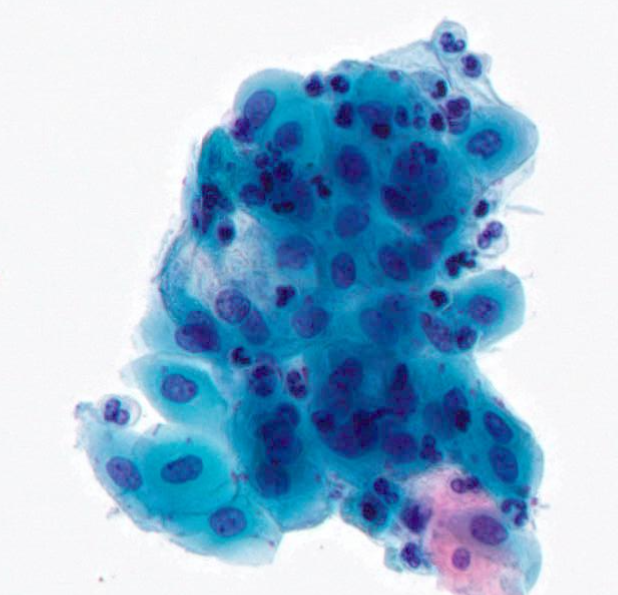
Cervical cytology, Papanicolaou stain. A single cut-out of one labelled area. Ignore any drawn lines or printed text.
Read as parabasal cell(s).